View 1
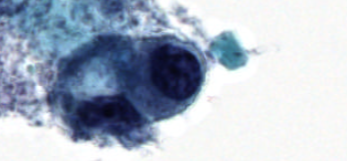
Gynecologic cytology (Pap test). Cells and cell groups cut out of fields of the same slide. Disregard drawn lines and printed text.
Read as endometrial cells.
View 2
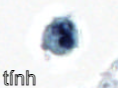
Read as polymorphonuclear neutrophil(s).